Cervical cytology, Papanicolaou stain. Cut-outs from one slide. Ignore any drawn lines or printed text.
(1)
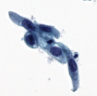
Seen here: HSIL (category: epithelial cell abnormality, squamous).
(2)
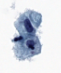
This shows LSIL.
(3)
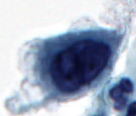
The finding here is HSIL.
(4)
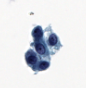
Seen here: ASC-H (category: epithelial cell abnormality, squamous).
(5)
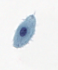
Parabasal cell(s).